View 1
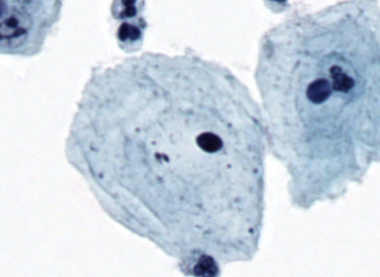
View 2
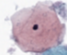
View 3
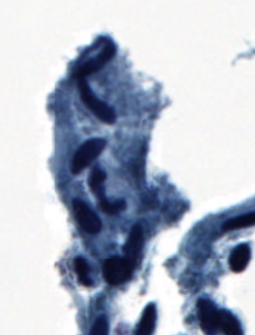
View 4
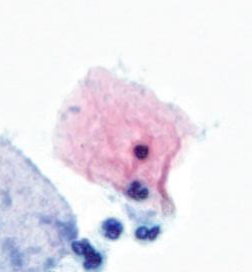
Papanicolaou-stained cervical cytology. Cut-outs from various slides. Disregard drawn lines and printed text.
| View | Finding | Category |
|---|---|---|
| 1 | superficial squamous cell(s) | normal cellular component |
| 2 | superficial squamous cell(s) | normal cellular component |
| 3 | HSIL | epithelial cell abnormality, squamous |
| 4 | superficial squamous cell(s) | normal cellular component |